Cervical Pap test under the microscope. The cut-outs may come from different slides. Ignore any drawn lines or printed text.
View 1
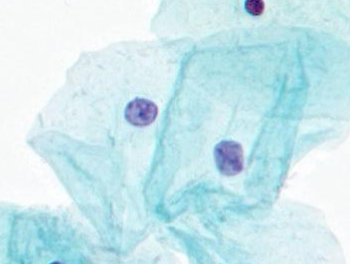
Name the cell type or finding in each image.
The finding here is intermediate squamous cell(s).
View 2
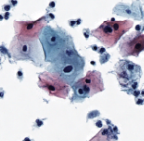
Interpretation: squamous cell(s) with a perinuclear halo.
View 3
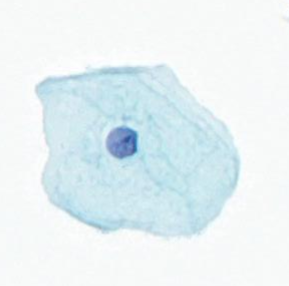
Intermediate squamous cell(s).
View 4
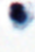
Polymorphonuclear neutrophil(s).
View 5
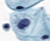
Seen here: intermediate squamous cell(s) (category: normal cellular component).
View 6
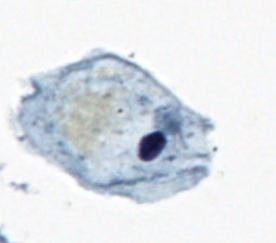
Superficial squamous cell(s). Category: normal cellular component.